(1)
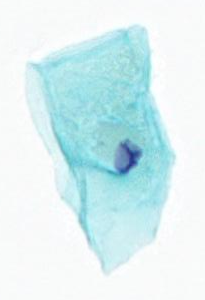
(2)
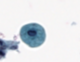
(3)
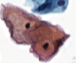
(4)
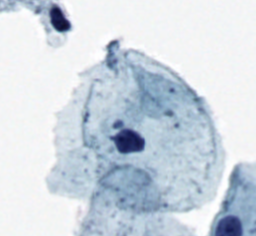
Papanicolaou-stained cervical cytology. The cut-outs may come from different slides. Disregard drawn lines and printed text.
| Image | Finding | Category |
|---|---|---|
| 1 | intermediate squamous cell(s) | normal cellular component |
| 2 | parabasal cell(s) | normal cellular component |
| 3 | superficial squamous cell(s) | normal cellular component |
| 4 | superficial squamous cell(s) | normal cellular component |